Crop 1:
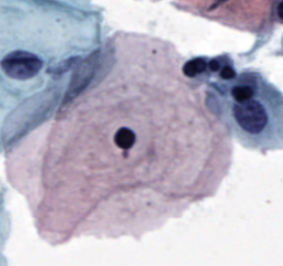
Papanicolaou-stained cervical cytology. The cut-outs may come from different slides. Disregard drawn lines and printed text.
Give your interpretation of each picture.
Read as superficial squamous cell(s).
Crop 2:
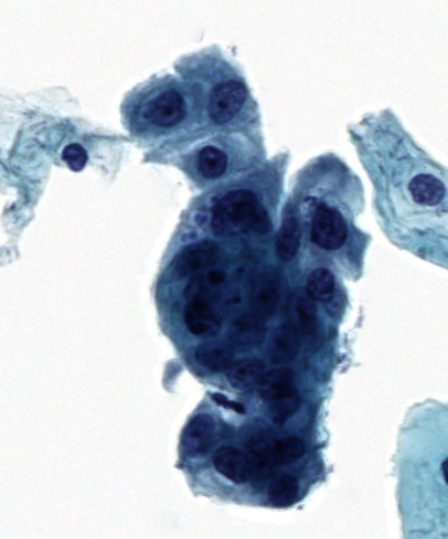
This shows LSIL.
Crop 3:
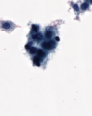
Read as ASC-US.
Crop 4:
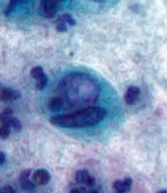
This shows squamous cell carcinoma.
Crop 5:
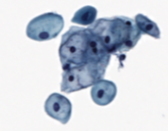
Seen here: squamous metaplasia (category: non-neoplastic finding).
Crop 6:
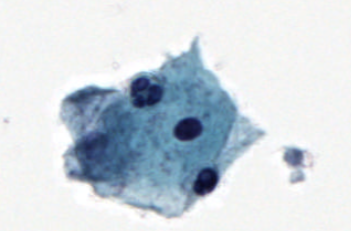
This shows superficial squamous cell(s).